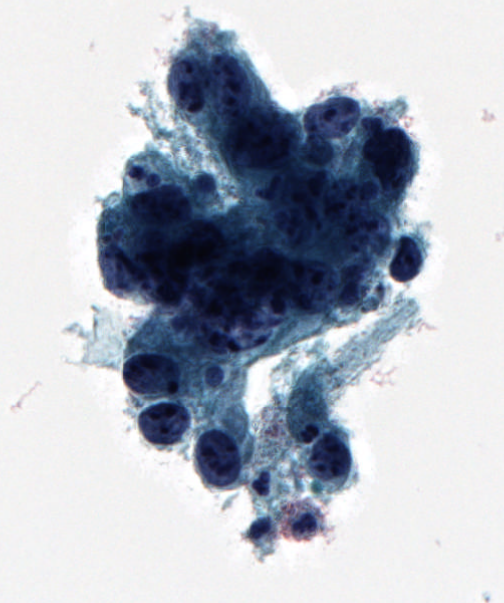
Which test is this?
Pap test, light microscopy.
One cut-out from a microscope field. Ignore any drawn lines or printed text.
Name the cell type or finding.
HSIL. Category: epithelial cell abnormality, squamous.